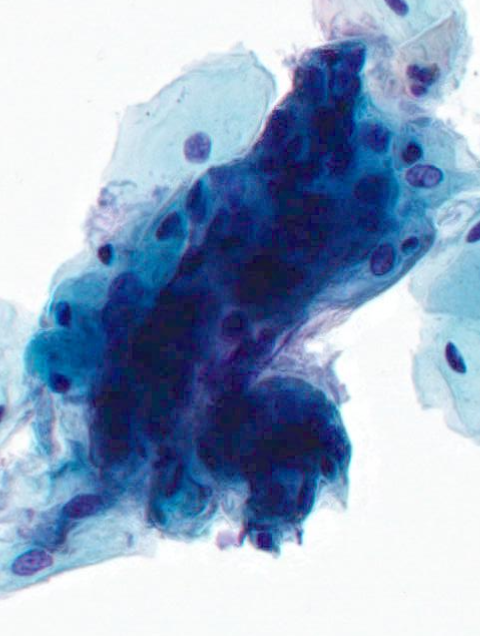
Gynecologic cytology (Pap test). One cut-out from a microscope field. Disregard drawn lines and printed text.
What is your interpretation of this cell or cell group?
Read as squamous metaplasia.